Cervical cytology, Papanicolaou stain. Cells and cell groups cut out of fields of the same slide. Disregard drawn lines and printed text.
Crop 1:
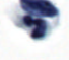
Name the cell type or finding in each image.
Interpretation: polymorphonuclear neutrophil(s).
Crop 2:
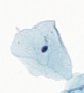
Read as superficial squamous cell(s).
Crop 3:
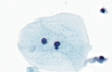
Interpretation: intermediate squamous cell(s).
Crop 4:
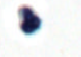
Interpretation: polymorphonuclear neutrophil(s).
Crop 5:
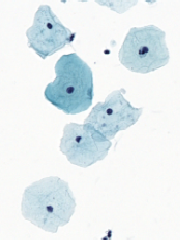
Intermediate squamous cell(s).